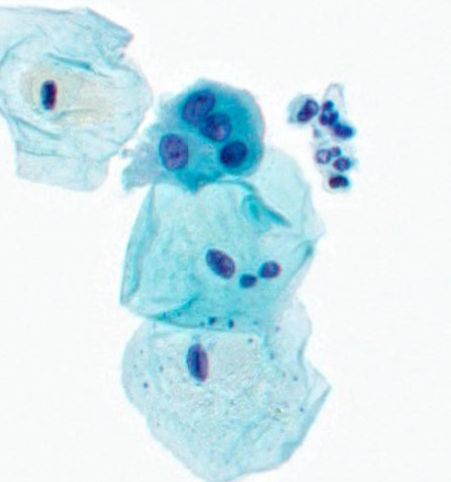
Cervical cytology, Papanicolaou stain.
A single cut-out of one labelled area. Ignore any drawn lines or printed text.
{"finding": "squamous metaplasia", "category": "non-neoplastic finding"}